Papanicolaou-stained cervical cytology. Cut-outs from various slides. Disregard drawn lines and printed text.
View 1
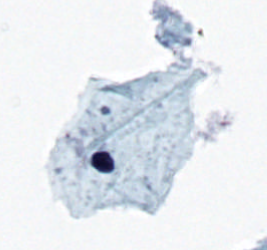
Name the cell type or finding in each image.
The finding here is superficial squamous cell(s).
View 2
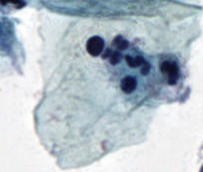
Interpretation: intermediate squamous cell(s).
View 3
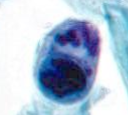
High-grade squamous intraepithelial lesion (HSIL). Category: epithelial cell abnormality, squamous.
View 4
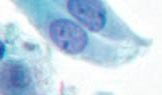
Read as endocervical glandular cell(s).
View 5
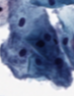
This shows Gardnerella vaginalis.
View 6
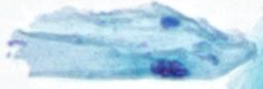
This shows intermediate squamous cell(s).
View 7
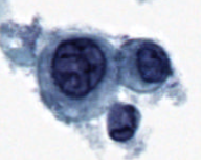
Interpretation: high-grade squamous intraepithelial lesion (HSIL).
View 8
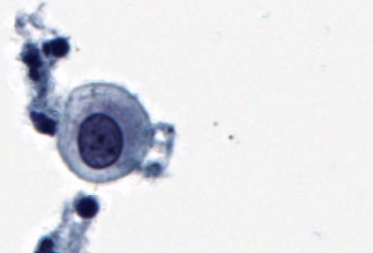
The finding here is parabasal cell(s).